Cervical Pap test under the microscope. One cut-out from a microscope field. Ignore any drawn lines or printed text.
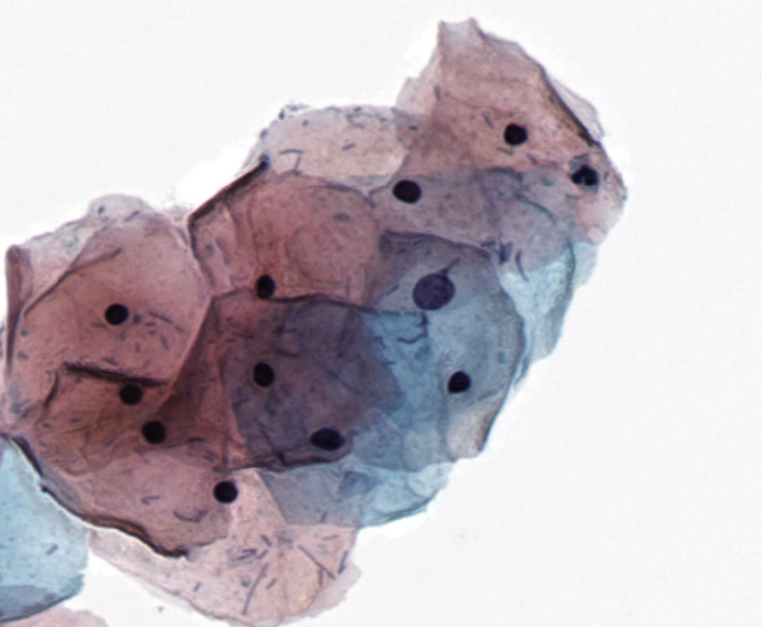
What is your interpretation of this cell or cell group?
This shows superficial squamous cell(s).